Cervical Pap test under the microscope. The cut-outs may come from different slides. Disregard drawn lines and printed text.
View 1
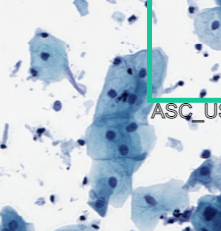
This shows intermediate squamous cell(s).
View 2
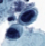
The finding here is HSIL.